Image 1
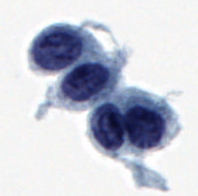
Pap test, light microscopy.
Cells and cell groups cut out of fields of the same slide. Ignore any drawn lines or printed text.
Finding: high-grade squamous intraepithelial lesion (HSIL)
Category: epithelial cell abnormality, squamous
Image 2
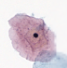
Finding: superficial squamous cell(s)
Category: normal cellular component
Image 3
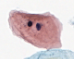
Finding: superficial squamous cell(s)
Category: normal cellular component
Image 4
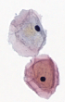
Finding: superficial squamous cell(s)
Category: normal cellular component
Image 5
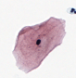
Finding: superficial squamous cell(s)
Category: normal cellular component
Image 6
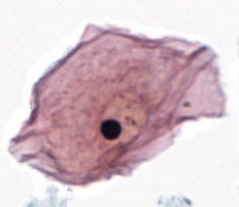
Finding: superficial squamous cell(s)
Category: normal cellular component
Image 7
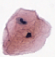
Finding: superficial squamous cell(s)
Category: normal cellular component
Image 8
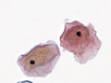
Finding: superficial squamous cell(s)
Category: normal cellular component